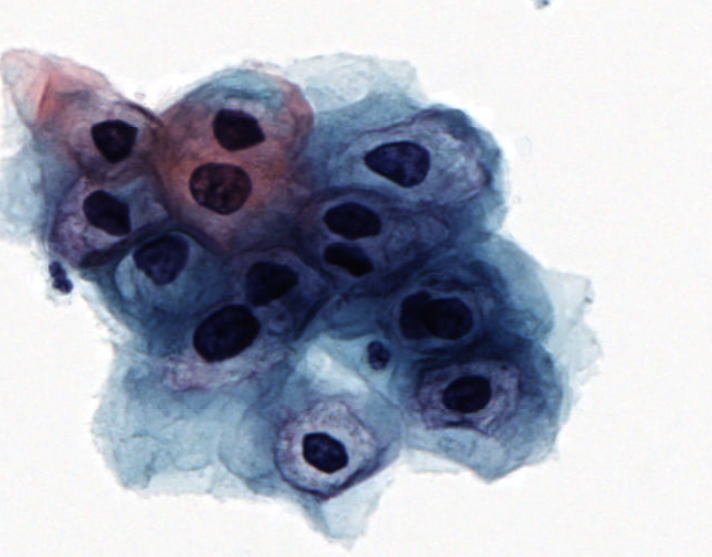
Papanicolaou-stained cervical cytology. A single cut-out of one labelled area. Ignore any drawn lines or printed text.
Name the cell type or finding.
This shows LSIL.